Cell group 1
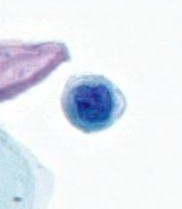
Cervical cytology, Papanicolaou stain.
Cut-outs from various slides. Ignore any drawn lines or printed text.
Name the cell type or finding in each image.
Read as high-grade squamous intraepithelial lesion (HSIL).
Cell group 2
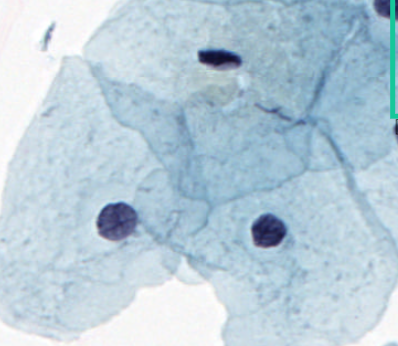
Seen here: intermediate squamous cell(s) (category: normal cellular component).
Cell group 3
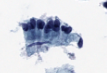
Endocervical cell(s).